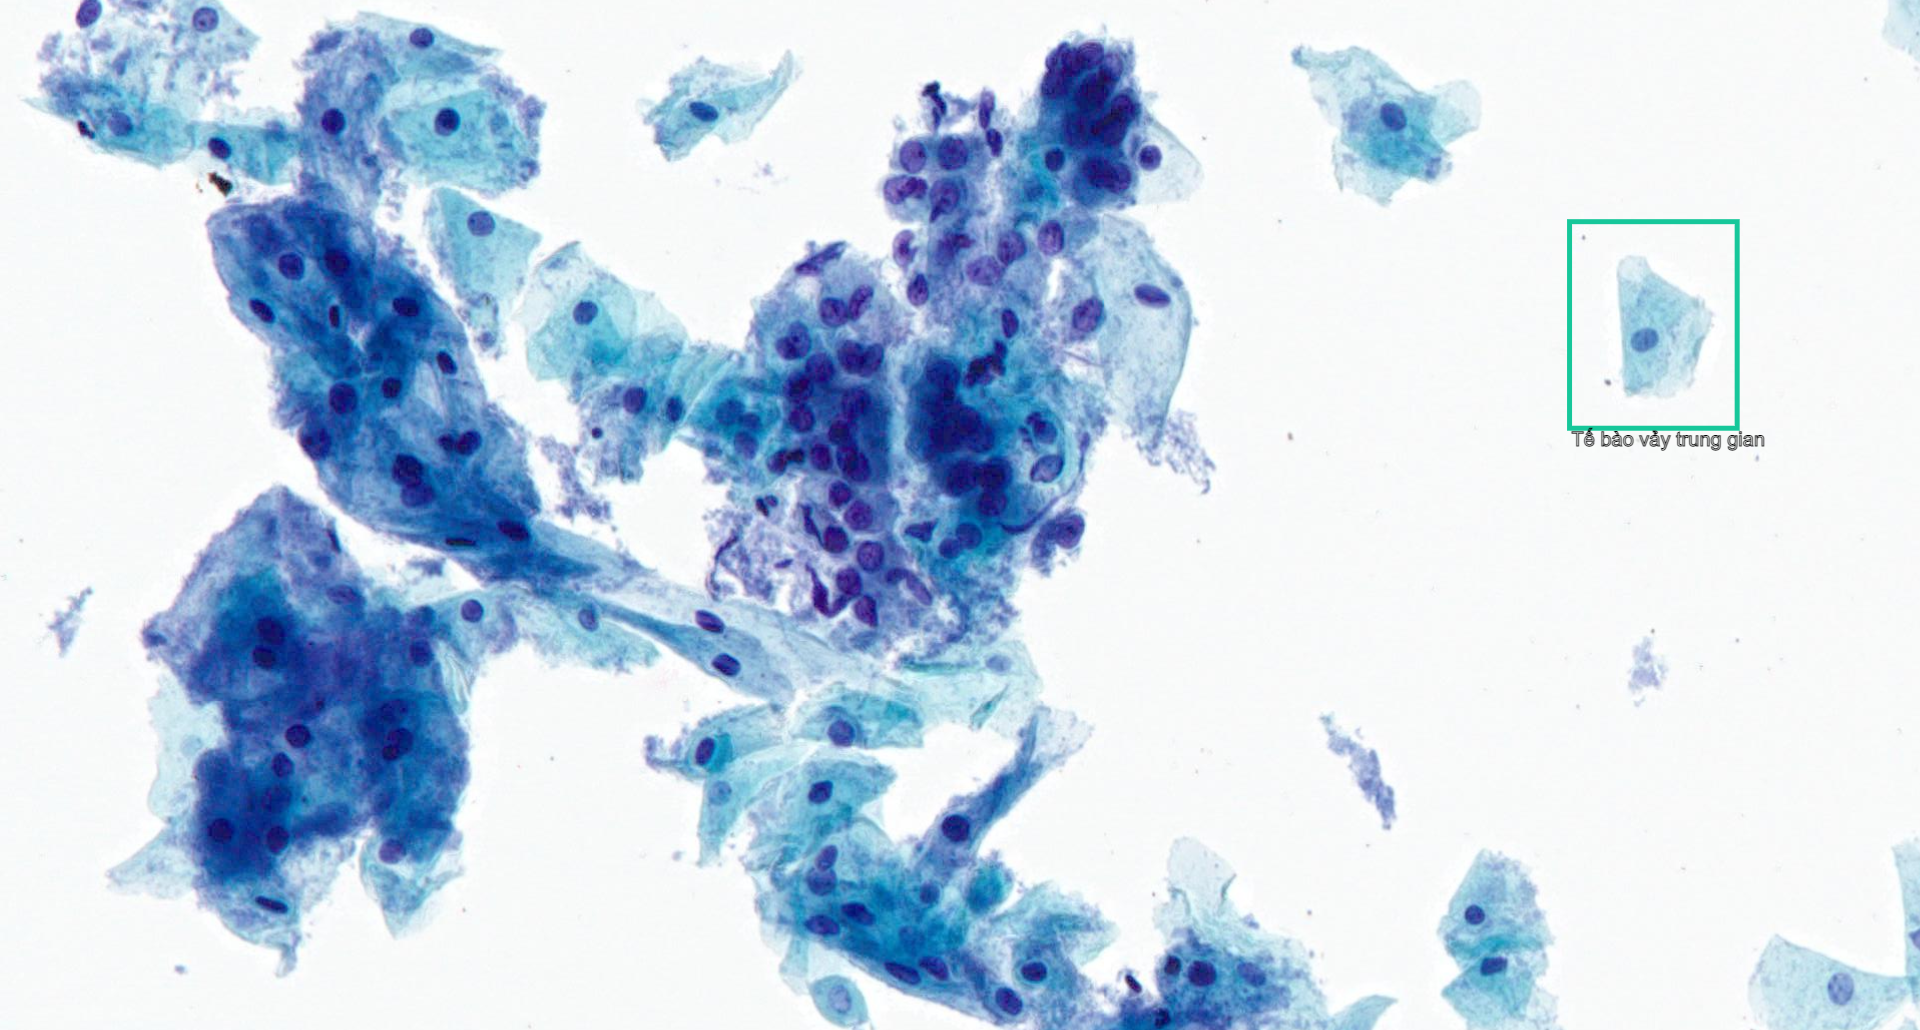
Cervical Pap test under the microscope.
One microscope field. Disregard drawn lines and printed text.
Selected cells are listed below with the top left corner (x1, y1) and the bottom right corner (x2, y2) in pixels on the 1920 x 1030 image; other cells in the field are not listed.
Gardnerella vaginalis (shift in flora suggestive of bacterial vaginosis) at x1=91, y1=477, x2=550, y2=975
Gardnerella vaginalis (shift in flora suggestive of bacterial vaginosis) at x1=263, y1=14, x2=567, y2=229
Endocervical glandular cell(s) at x1=730, y1=230, x2=916, y2=611
Endocervical glandular cell(s) at x1=861, y1=67, x2=1015, y2=313
Endocervical glandular cell(s) at x1=1008, y1=0, x2=1168, y2=201
Intermediate squamous cell(s) at x1=1570, y1=222, x2=1737, y2=428